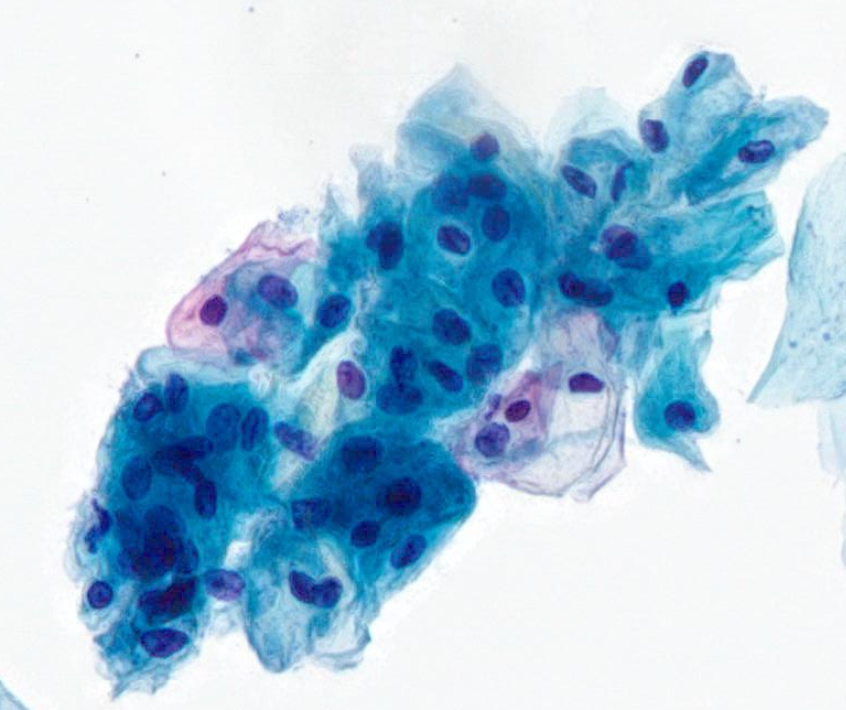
Pap test, light microscopy.
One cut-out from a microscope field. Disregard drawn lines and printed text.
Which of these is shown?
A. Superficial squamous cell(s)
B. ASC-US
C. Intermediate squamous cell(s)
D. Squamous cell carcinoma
C. Intermediate squamous cell(s)